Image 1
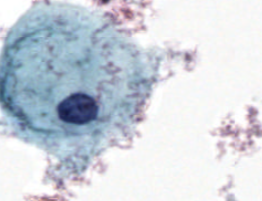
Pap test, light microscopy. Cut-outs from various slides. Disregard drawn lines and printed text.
Seen here: intermediate squamous cell(s) (category: normal cellular component).
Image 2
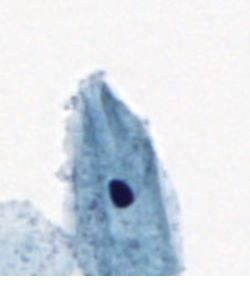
Seen here: superficial squamous cell(s) (category: normal cellular component).
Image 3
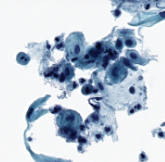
Parabasal cell(s).
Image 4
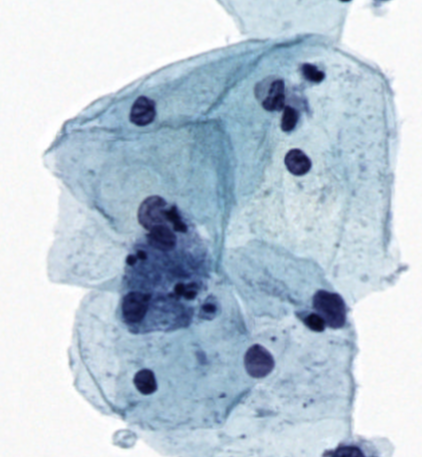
Intermediate squamous cell(s).